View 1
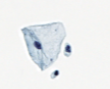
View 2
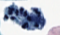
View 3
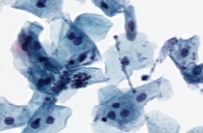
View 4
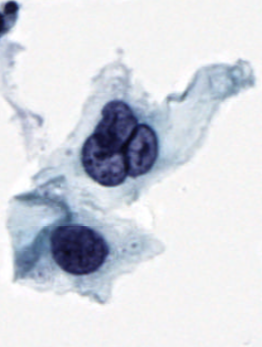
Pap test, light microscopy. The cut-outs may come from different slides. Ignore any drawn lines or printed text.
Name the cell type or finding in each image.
View 1: intermediate squamous cell(s)
View 2: polymorphonuclear neutrophil(s)
View 3: fungal organisms morphologically consistent with Candida spp.
View 4: high-grade squamous intraepithelial lesion (HSIL)